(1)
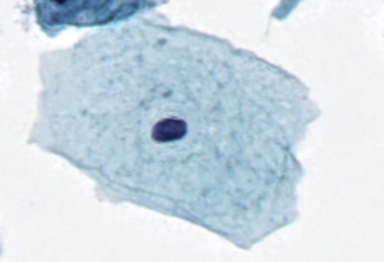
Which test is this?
Papanicolaou-stained cervical cytology.
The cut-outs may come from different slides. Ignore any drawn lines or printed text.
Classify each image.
Superficial squamous cell(s).
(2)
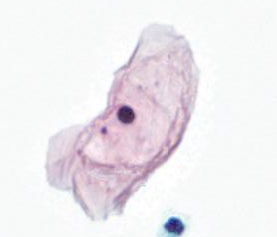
The finding here is superficial squamous cell(s).
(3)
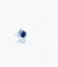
Interpretation: polymorphonuclear neutrophil(s).
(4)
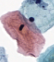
This shows superficial squamous cell(s).
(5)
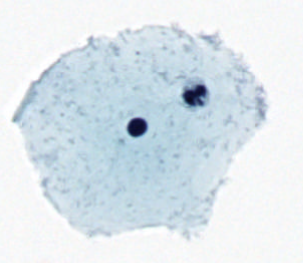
Superficial squamous cell(s).
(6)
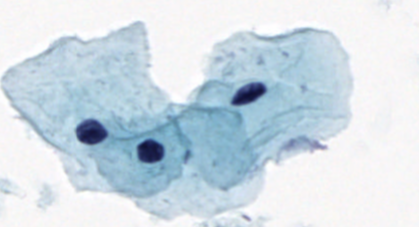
This shows intermediate squamous cell(s).
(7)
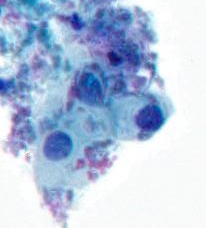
Atypical squamous cells, cannot exclude HSIL (ASC-H). Category: epithelial cell abnormality, squamous.
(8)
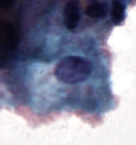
This shows squamous cell(s) with repair.